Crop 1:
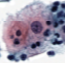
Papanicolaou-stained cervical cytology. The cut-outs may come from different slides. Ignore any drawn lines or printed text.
Finding: Gardnerella vaginalis (shift in flora suggestive of bacterial vaginosis)
Category: organism
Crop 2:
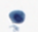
Finding: squamous metaplasia
Category: non-neoplastic finding
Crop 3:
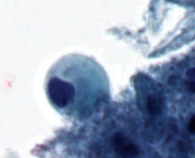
Finding: parabasal cell(s)
Category: normal cellular component
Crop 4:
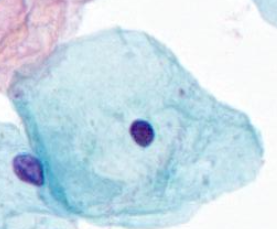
Finding: superficial squamous cell(s)
Category: normal cellular component